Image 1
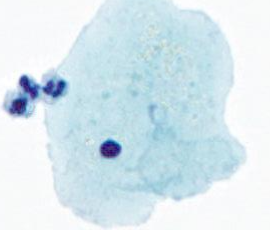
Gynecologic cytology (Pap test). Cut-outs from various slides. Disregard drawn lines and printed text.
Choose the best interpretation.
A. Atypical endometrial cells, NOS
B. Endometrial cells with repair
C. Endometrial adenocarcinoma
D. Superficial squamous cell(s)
D. Superficial squamous cell(s)
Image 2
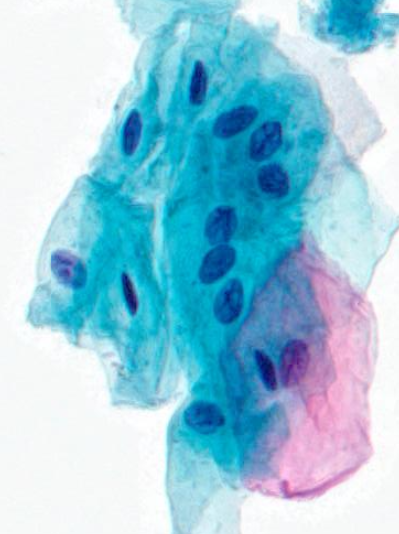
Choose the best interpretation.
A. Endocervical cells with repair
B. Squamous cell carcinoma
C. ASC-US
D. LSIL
C. ASC-US
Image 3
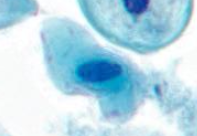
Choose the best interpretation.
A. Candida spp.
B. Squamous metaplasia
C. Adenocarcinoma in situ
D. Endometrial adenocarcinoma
B. Squamous metaplasia